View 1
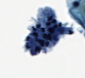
Cervical cytology, Papanicolaou stain.
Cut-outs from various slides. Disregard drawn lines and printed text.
{"finding": "neutrophil(s)"}
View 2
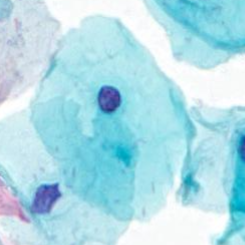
{"finding": "superficial squamous cell(s)", "category": "normal cellular component"}
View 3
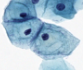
{"finding": "intermediate squamous cell(s)", "category": "normal cellular component"}